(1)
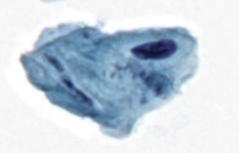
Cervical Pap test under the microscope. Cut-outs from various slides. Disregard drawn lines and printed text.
Finding: superficial squamous cell(s)
Category: normal cellular component
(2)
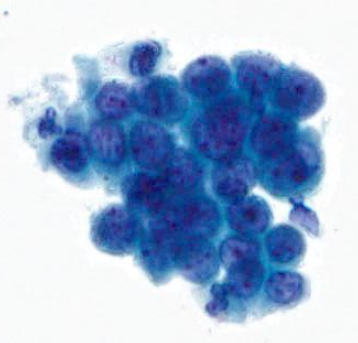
Finding: endocervical glandular cell(s)
Category: normal cellular component
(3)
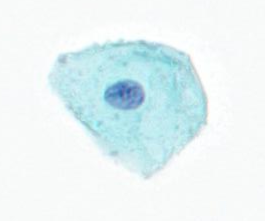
Finding: intermediate squamous cell(s)
Category: normal cellular component
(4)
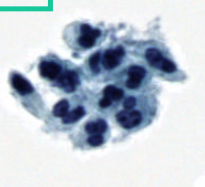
Finding: neutrophil(s)
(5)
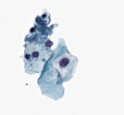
Finding: ASC-US
Category: epithelial cell abnormality, squamous
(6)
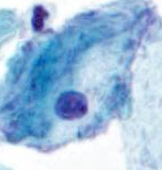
Finding: Gardnerella vaginalis
Category: organism